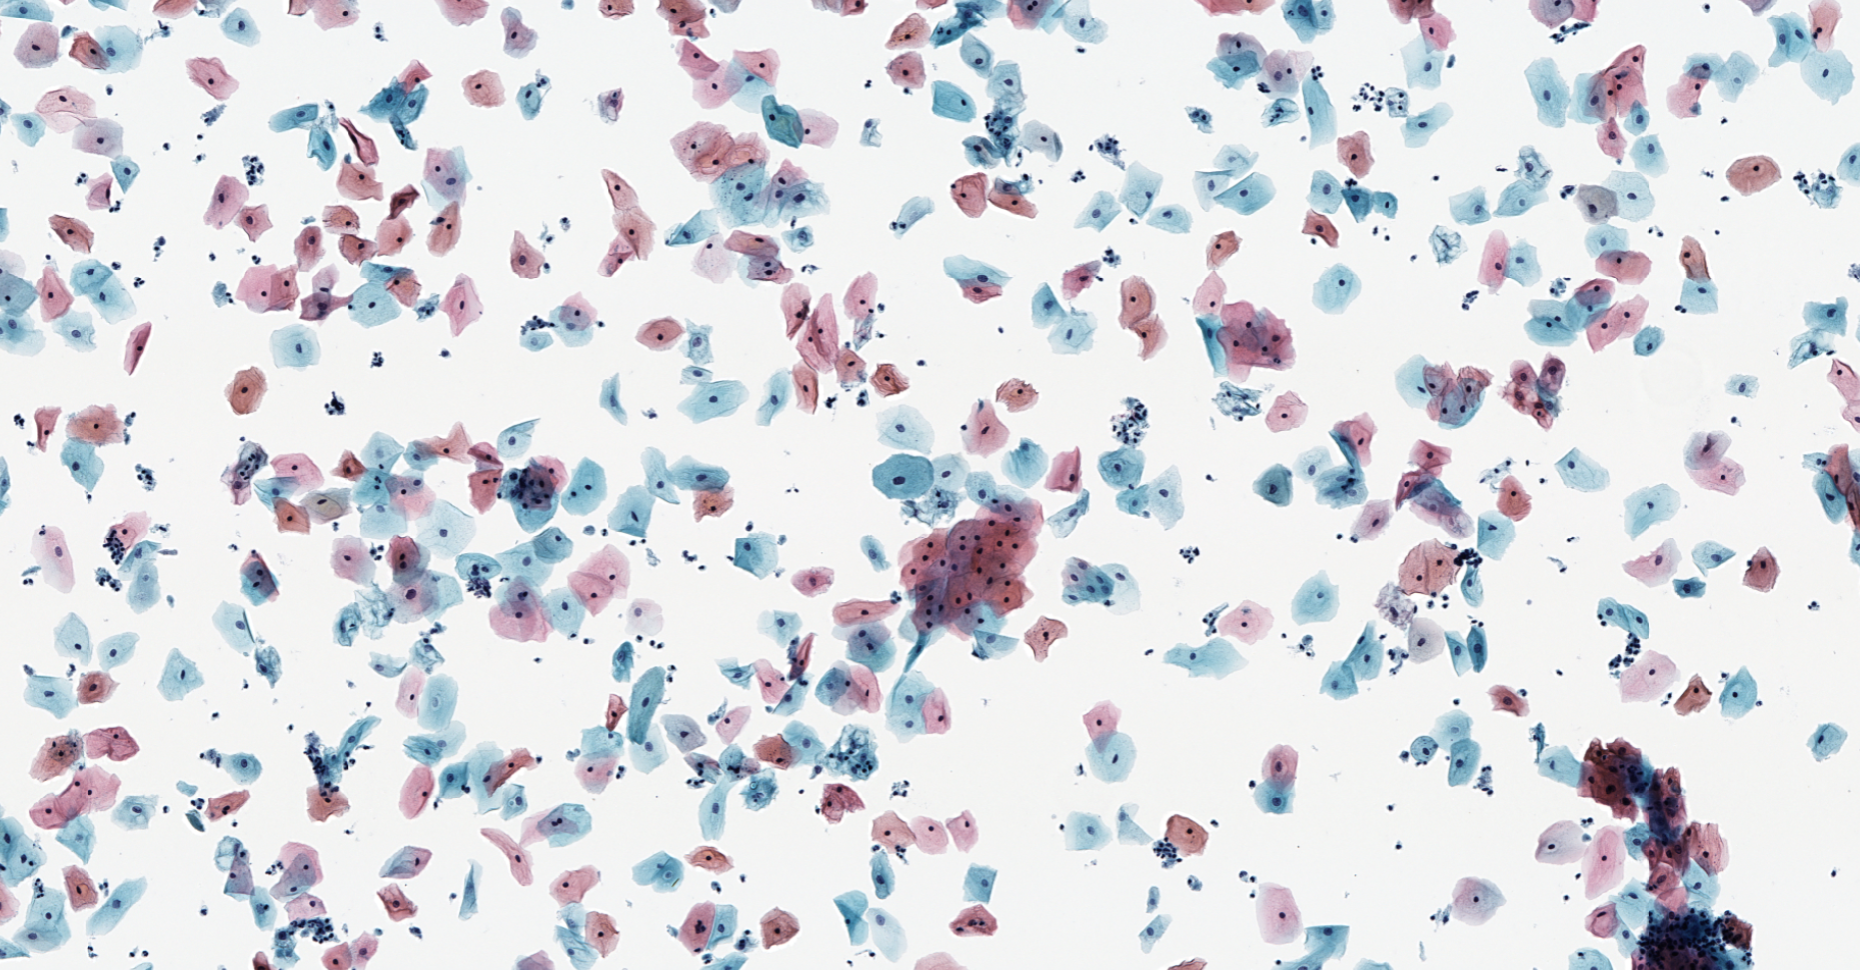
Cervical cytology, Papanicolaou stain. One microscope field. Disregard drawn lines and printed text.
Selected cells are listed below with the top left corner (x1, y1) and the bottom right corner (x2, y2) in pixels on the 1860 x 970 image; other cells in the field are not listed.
1. Intermediate squamous cell(s): x1=826, y1=421, x2=973, y2=549